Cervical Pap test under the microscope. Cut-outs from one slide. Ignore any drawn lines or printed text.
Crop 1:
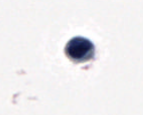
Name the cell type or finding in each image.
Read as neutrophil(s).
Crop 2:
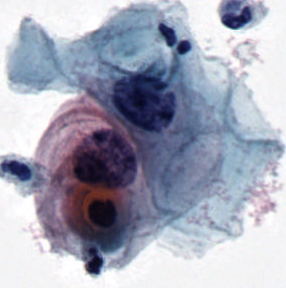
Interpretation: LSIL.